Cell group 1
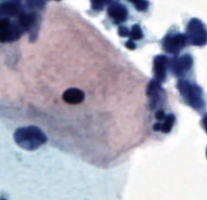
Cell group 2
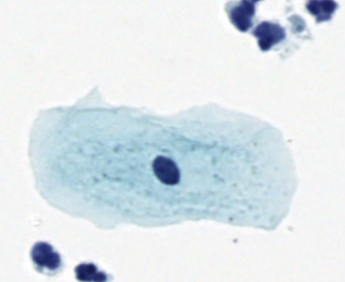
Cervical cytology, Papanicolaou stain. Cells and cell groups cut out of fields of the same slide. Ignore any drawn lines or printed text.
Cell group 1: superficial squamous cell(s)
Cell group 2: superficial squamous cell(s)